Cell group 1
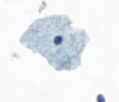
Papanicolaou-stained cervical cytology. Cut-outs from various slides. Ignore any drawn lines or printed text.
Finding: intermediate squamous cell(s)
Category: normal cellular component
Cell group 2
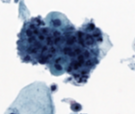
Finding: squamous metaplasia
Category: non-neoplastic finding
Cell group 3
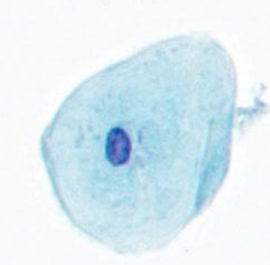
Finding: intermediate squamous cell(s)
Category: normal cellular component
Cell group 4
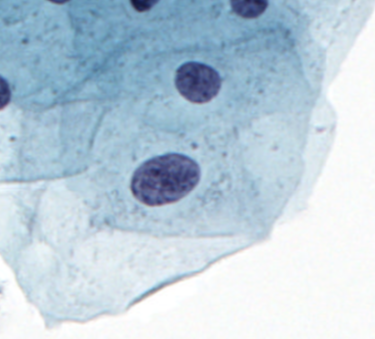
Finding: ASC-US
Category: epithelial cell abnormality, squamous
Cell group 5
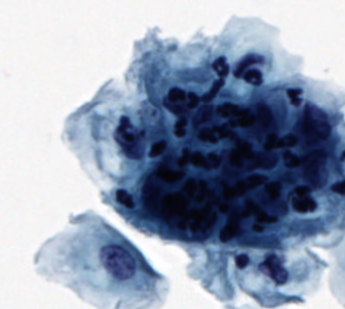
Finding: intermediate squamous cell(s)
Category: normal cellular component
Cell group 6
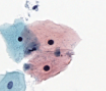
Finding: superficial squamous cell(s)
Category: normal cellular component